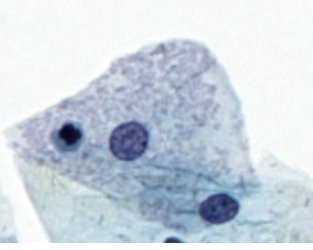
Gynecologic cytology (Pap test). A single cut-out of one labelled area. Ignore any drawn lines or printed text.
{"finding": "intermediate squamous cell(s)", "category": "normal cellular component"}